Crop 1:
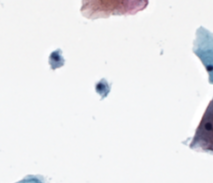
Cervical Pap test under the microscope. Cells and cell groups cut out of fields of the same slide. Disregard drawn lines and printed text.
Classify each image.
Read as Trichomonas vaginalis.
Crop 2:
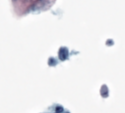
Seen here: Trichomonas vaginalis (category: organism).
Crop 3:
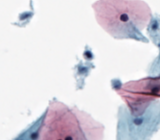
This shows Trichomonas vaginalis.
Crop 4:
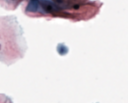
Read as Trichomonas vaginalis.